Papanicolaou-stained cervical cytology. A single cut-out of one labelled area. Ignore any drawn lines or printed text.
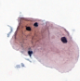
This shows superficial squamous cell(s).